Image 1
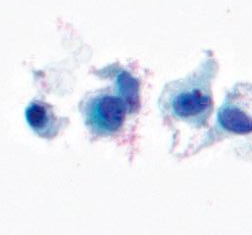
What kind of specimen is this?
Cervical cytology, Papanicolaou stain.
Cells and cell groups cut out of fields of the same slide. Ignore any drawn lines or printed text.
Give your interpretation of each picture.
Read as high-grade squamous intraepithelial lesion (HSIL).
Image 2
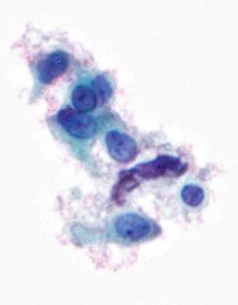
High-grade squamous intraepithelial lesion (HSIL).
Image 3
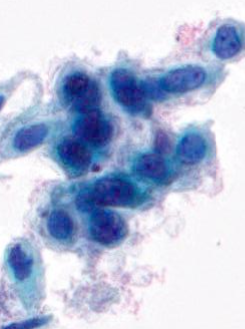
High-grade squamous intraepithelial lesion (HSIL).
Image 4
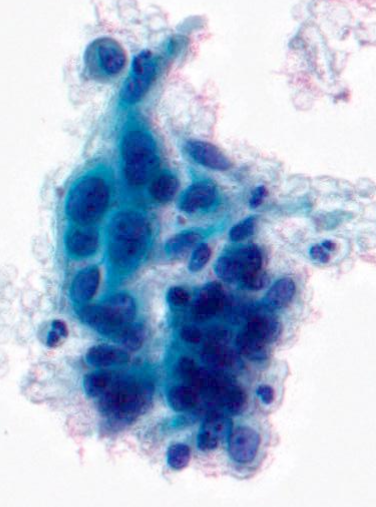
High-grade squamous intraepithelial lesion (HSIL).
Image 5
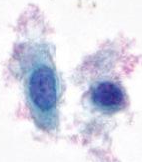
The finding here is low-grade squamous intraepithelial lesion (LSIL).